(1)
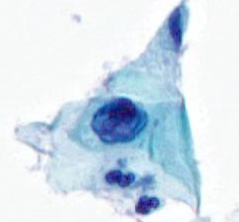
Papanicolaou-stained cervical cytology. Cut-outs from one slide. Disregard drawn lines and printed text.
The finding here is ASC-US.
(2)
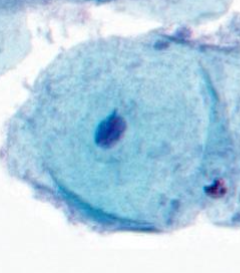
Intermediate squamous cell(s). Category: normal cellular component.
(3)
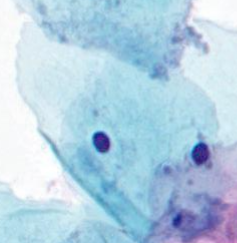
Seen here: superficial squamous cell(s) (category: normal cellular component).
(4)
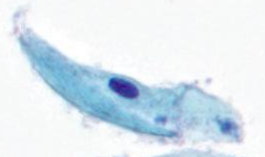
The finding here is superficial squamous cell(s).
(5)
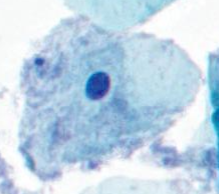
Seen here: intermediate squamous cell(s) (category: normal cellular component).